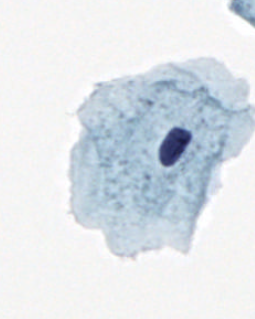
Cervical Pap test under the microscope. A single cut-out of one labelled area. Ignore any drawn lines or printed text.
The finding here is intermediate squamous cell(s).